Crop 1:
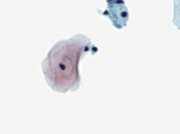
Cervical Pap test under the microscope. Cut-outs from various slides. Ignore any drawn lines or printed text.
Finding: superficial squamous cell(s)
Category: normal cellular component
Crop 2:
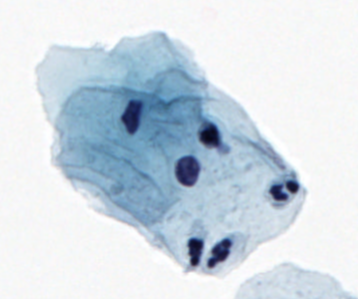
Finding: intermediate squamous cell(s)
Category: normal cellular component
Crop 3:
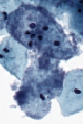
Finding: shift in flora suggestive of bacterial vaginosis
Category: organism